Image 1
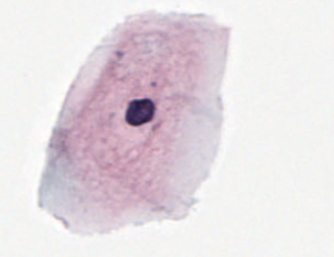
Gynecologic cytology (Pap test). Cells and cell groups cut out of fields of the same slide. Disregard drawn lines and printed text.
Finding: superficial squamous cell(s)
Category: normal cellular component
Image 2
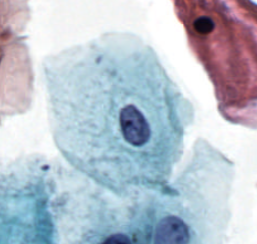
Finding: intermediate squamous cell(s)
Category: normal cellular component
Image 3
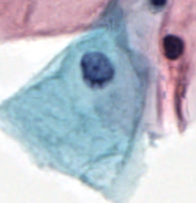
Finding: intermediate squamous cell(s)
Category: normal cellular component
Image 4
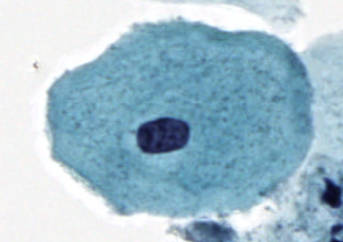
Finding: intermediate squamous cell(s)
Category: normal cellular component